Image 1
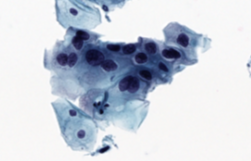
Gynecologic cytology (Pap test).
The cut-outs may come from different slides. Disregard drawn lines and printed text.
Seen here: HSIL (category: epithelial cell abnormality, squamous).
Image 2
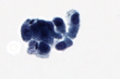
Endocervical cell(s).
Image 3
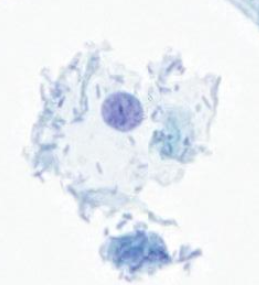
This shows intermediate squamous cell(s).
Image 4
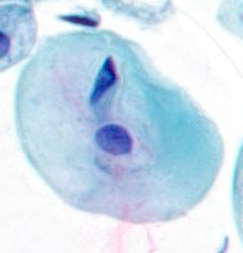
Read as intermediate squamous cell(s).
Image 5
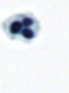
Neutrophil(s).
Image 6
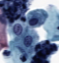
The finding here is squamous cell(s) with repair.